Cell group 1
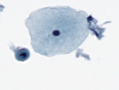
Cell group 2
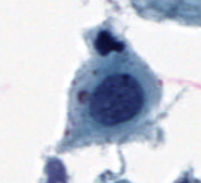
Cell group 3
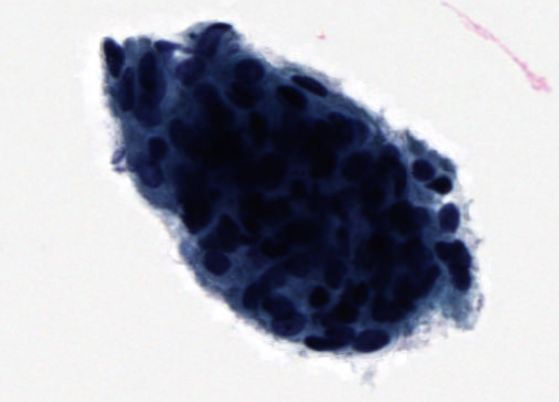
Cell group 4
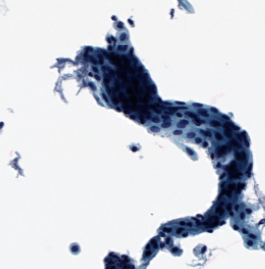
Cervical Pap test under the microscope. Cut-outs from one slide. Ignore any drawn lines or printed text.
Cell group 1: superficial squamous cell(s)
Cell group 2: atypical squamous cells, cannot exclude HSIL (ASC-H)
Cell group 3: endometrial cells
Cell group 4: endocervical glandular cell(s)